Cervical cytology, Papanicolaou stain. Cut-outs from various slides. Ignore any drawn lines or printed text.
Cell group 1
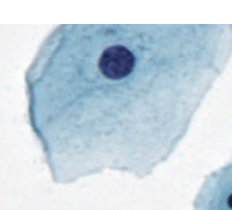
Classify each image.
Interpretation: intermediate squamous cell(s).
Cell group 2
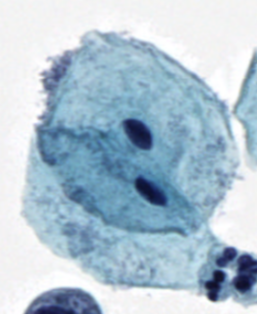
The finding here is intermediate squamous cell(s).